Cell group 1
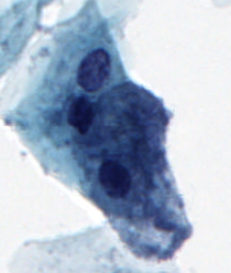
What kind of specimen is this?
Pap test, light microscopy.
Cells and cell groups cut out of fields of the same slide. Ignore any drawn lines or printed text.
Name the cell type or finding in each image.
Seen here: Gardnerella vaginalis (category: organism).
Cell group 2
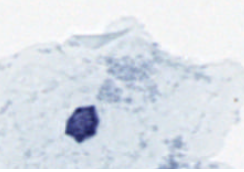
Read as intermediate squamous cell(s).
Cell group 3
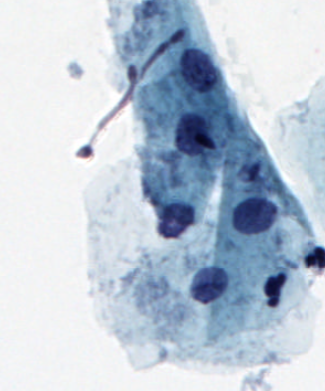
Fungal organisms morphologically consistent with Candida spp.